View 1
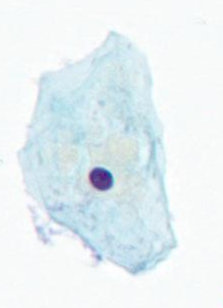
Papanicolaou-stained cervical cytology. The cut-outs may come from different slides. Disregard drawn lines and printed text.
Interpretation: superficial squamous cell(s).
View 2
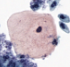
Superficial squamous cell(s).
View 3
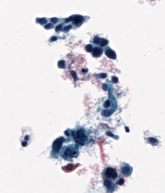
Read as squamous cell carcinoma.
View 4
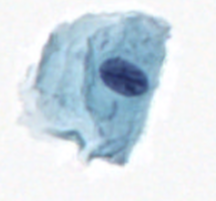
Seen here: intermediate squamous cell(s) (category: normal cellular component).